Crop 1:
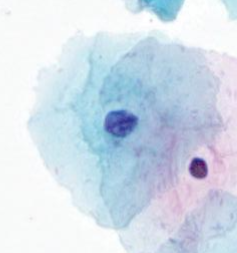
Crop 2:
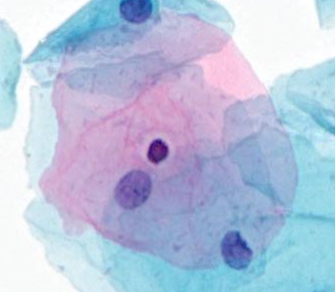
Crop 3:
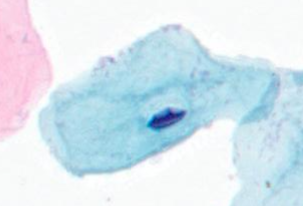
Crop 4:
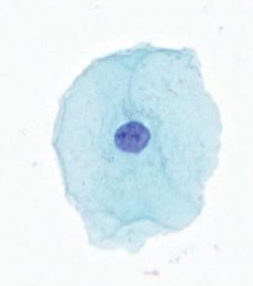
Cervical Pap test under the microscope.
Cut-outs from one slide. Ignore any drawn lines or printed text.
{"crop_1": "intermediate squamous cell(s)", "crop_2": "superficial squamous cell(s)", "crop_3": "intermediate squamous cell(s)", "crop_4": "intermediate squamous cell(s)"}